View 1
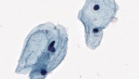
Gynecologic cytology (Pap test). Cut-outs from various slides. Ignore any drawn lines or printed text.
This shows intermediate squamous cell(s).
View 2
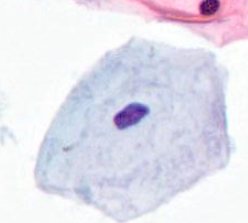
Interpretation: superficial squamous cell(s).
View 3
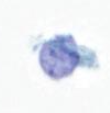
Read as lymphocyte(s).
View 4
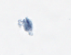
This shows Trichomonas vaginalis.